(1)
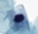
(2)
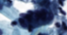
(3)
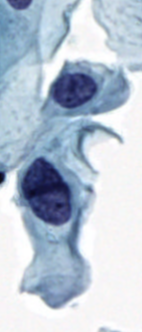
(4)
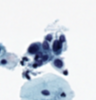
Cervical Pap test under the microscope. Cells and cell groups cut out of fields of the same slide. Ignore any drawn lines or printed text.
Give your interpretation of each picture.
Image 1: ASC-H
Image 2: endocervical glandular cell(s)
Image 3: HSIL
Image 4: HSIL